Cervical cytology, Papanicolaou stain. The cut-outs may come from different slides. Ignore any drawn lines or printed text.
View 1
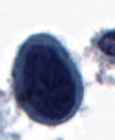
{"finding": "ASC-H", "category": "epithelial cell abnormality, squamous"}
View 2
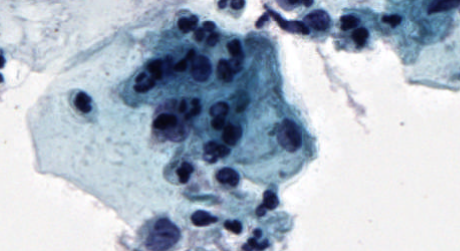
{"finding": "intermediate squamous cell(s)", "category": "normal cellular component"}
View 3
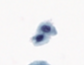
{"finding": "ASC-H", "category": "epithelial cell abnormality, squamous"}